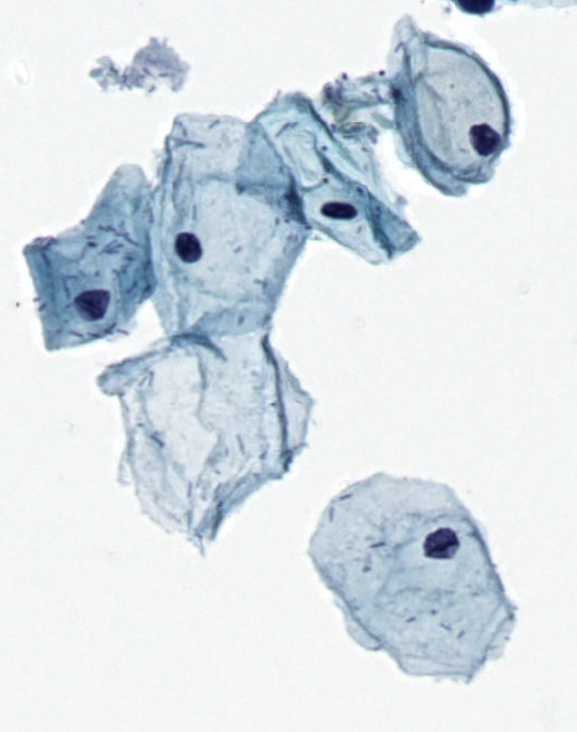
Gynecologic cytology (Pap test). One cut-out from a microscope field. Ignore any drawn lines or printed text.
Interpretation: intermediate squamous cell(s).